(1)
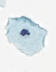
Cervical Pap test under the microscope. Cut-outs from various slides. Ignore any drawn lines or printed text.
Intermediate squamous cell(s). Category: normal cellular component.
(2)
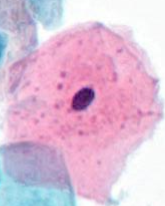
Seen here: superficial squamous cell(s) (category: normal cellular component).
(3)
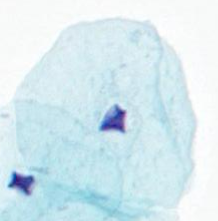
Read as superficial squamous cell(s).